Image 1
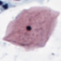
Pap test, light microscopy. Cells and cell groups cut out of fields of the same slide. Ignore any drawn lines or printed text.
{"finding": "superficial squamous cell(s)", "category": "normal cellular component"}
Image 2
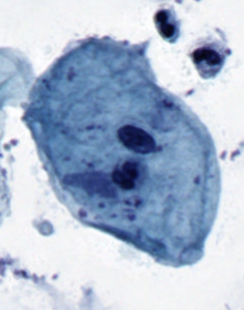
{"finding": "intermediate squamous cell(s)", "category": "normal cellular component"}
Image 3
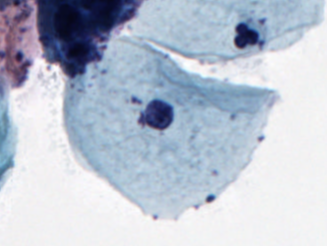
{"finding": "intermediate squamous cell(s)", "category": "normal cellular component"}
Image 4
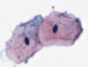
{"finding": "superficial squamous cell(s)", "category": "normal cellular component"}
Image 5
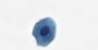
{"finding": "parabasal cell(s)", "category": "normal cellular component"}
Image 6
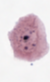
{"finding": "superficial squamous cell(s)", "category": "normal cellular component"}